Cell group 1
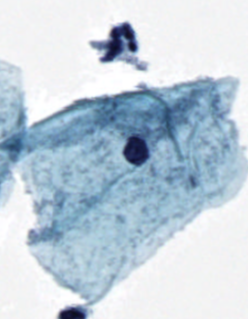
Gynecologic cytology (Pap test).
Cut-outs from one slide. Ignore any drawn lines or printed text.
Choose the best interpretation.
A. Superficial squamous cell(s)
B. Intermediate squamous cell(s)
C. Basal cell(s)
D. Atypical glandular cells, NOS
A. Superficial squamous cell(s)
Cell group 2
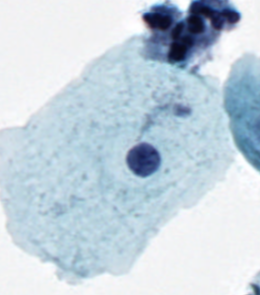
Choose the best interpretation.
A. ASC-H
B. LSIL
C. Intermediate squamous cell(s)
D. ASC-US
C. Intermediate squamous cell(s)
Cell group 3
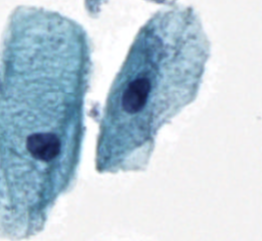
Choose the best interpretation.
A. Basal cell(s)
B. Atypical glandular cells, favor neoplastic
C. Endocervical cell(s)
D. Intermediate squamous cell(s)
D. Intermediate squamous cell(s)